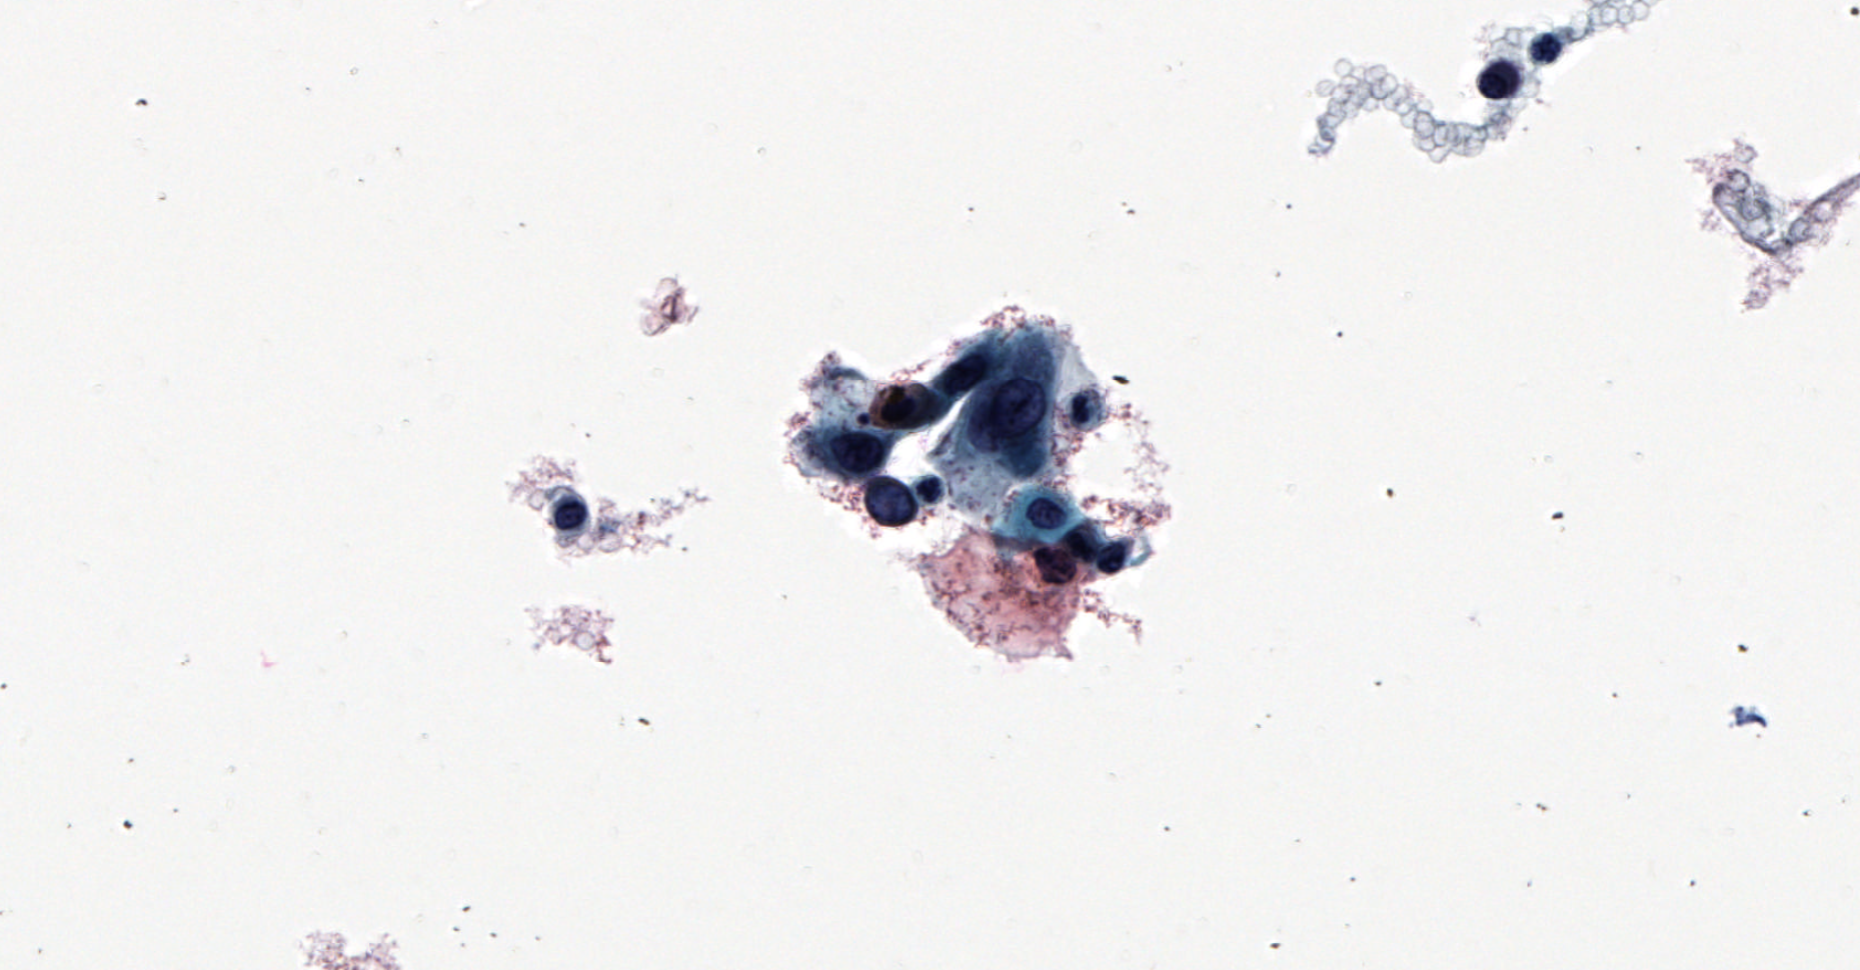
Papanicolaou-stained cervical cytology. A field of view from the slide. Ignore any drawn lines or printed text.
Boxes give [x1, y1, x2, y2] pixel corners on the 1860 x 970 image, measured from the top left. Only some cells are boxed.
1. ASC-H: [498, 468, 647, 592]
2. ASC-H: [1462, 2, 1636, 201]